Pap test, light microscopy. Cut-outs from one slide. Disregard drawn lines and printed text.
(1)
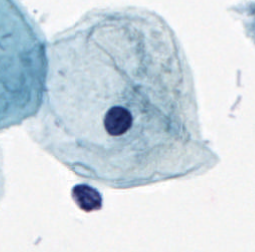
Seen here: intermediate squamous cell(s) (category: normal cellular component).
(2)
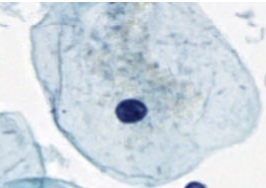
Intermediate squamous cell(s). Category: normal cellular component.
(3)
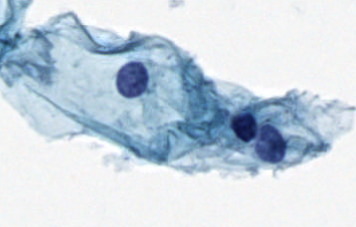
The finding here is intermediate squamous cell(s).
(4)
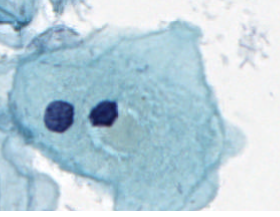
Read as intermediate squamous cell(s).
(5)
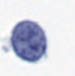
This shows lymphocyte(s).
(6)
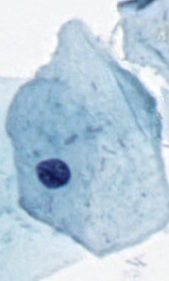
Interpretation: intermediate squamous cell(s).
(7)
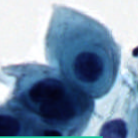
This shows squamous metaplasia.
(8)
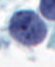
The finding here is lymphocyte(s).